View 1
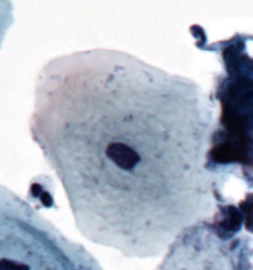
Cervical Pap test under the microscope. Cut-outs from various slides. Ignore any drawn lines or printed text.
Seen here: superficial squamous cell(s) (category: normal cellular component).
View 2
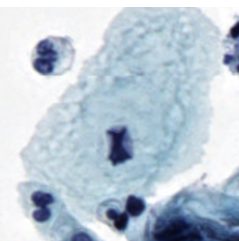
Superficial squamous cell(s). Category: normal cellular component.
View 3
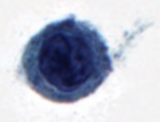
Read as ASC-H.
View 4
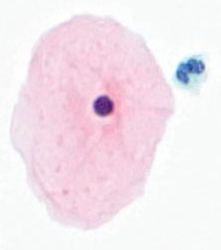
Seen here: superficial squamous cell(s) (category: normal cellular component).
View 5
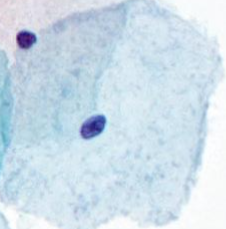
Interpretation: superficial squamous cell(s).
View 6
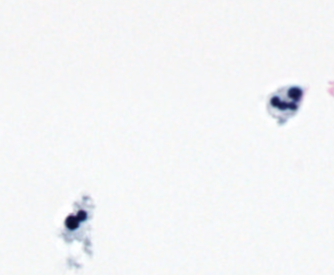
The finding here is neutrophil(s).
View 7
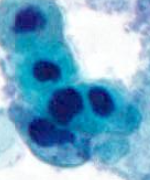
HSIL. Category: epithelial cell abnormality, squamous.
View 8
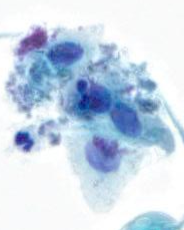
Seen here: LSIL (category: epithelial cell abnormality, squamous).